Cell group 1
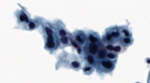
Cervical cytology, Papanicolaou stain.
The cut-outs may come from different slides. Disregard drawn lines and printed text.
Finding: high-grade squamous intraepithelial lesion (HSIL)
Category: epithelial cell abnormality, squamous
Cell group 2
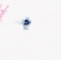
Finding: polymorphonuclear neutrophil(s)
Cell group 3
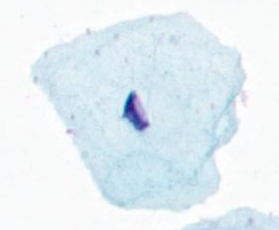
Finding: intermediate squamous cell(s)
Category: normal cellular component
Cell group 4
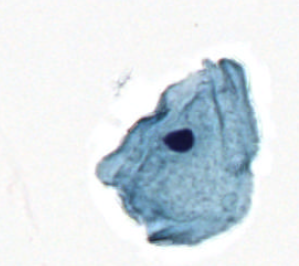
Finding: superficial squamous cell(s)
Category: normal cellular component